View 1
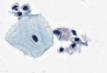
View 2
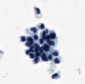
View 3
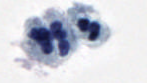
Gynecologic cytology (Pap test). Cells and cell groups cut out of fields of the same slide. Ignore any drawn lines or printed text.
View 1: intermediate squamous cell(s)
View 2: polymorphonuclear neutrophil(s)
View 3: polymorphonuclear neutrophil(s)